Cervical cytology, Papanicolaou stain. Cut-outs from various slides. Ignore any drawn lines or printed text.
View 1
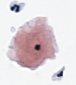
Finding: superficial squamous cell(s)
Category: normal cellular component
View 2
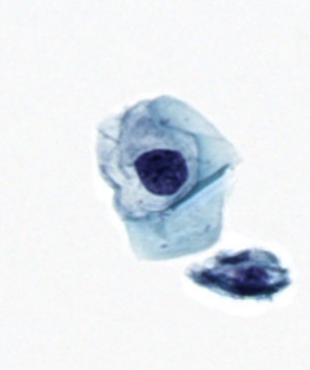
Finding: atypical squamous cells of undetermined significance (ASC-US)
Category: epithelial cell abnormality, squamous
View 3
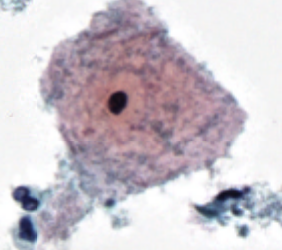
Finding: superficial squamous cell(s)
Category: normal cellular component
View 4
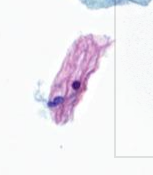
Finding: superficial squamous cell(s)
Category: normal cellular component
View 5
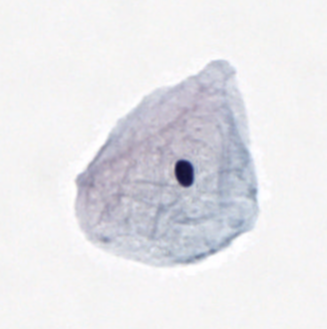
Finding: superficial squamous cell(s)
Category: normal cellular component
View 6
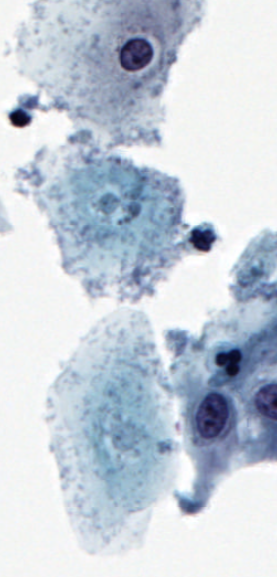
Finding: Gardnerella vaginalis (shift in flora suggestive of bacterial vaginosis)
Category: organism